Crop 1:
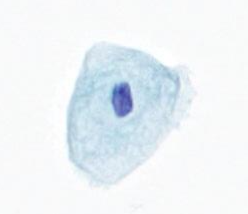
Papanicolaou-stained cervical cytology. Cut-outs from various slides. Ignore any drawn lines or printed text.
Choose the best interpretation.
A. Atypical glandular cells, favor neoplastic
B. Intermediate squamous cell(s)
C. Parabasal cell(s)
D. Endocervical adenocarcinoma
B. Intermediate squamous cell(s)
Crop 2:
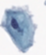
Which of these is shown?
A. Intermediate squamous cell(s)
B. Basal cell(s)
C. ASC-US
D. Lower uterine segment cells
A. Intermediate squamous cell(s)
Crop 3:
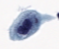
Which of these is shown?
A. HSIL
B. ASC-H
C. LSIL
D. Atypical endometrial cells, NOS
C. LSIL